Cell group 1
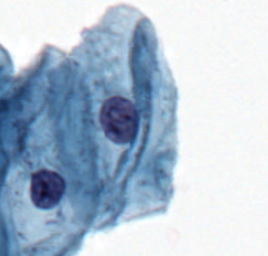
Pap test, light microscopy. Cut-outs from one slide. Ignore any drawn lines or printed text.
Seen here: intermediate squamous cell(s) (category: normal cellular component).
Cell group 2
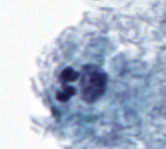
Interpretation: neutrophil(s).
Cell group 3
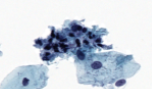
The finding here is neutrophil(s).